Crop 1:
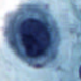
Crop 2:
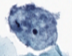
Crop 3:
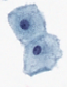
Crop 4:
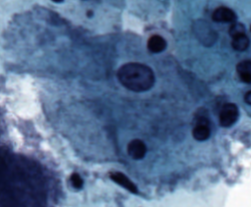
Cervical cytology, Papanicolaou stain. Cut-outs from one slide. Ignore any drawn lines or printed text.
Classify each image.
Crop 1: ASC-H
Crop 2: Gardnerella vaginalis (shift in flora suggestive of bacterial vaginosis)
Crop 3: intermediate squamous cell(s)
Crop 4: intermediate squamous cell(s)